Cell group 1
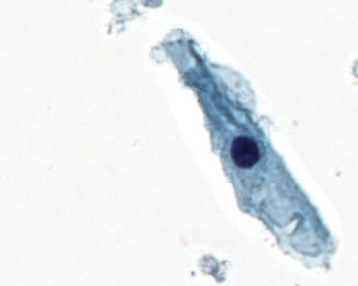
Papanicolaou-stained cervical cytology.
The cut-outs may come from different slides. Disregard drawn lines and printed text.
{"finding": "intermediate squamous cell(s)", "category": "normal cellular component"}
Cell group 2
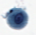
{"finding": "squamous metaplasia", "category": "non-neoplastic finding"}
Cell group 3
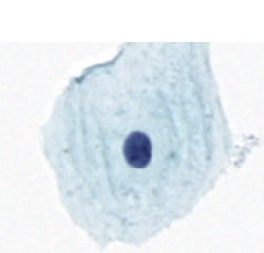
{"finding": "intermediate squamous cell(s)", "category": "normal cellular component"}
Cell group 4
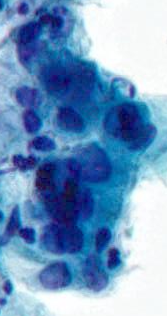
{"finding": "atypical glandular cells, favor neoplastic", "category": "epithelial cell abnormality, glandular"}
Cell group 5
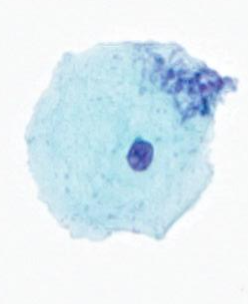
{"finding": "intermediate squamous cell(s)", "category": "normal cellular component"}